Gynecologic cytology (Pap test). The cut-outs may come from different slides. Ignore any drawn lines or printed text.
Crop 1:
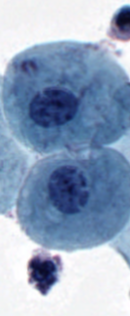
Seen here: squamous metaplasia (category: non-neoplastic finding).
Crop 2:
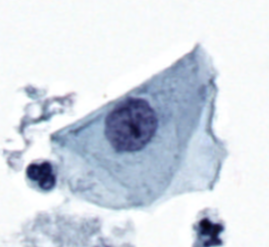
This shows ASC-US.
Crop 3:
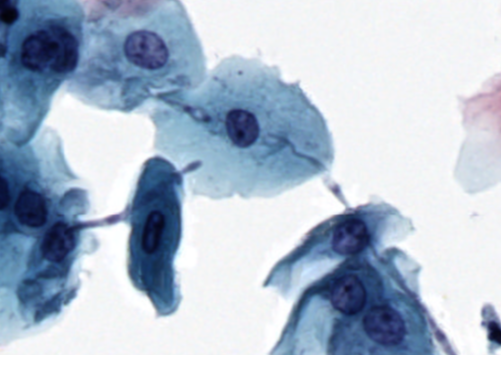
This shows Candida spp.
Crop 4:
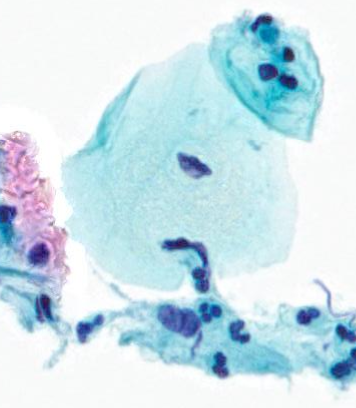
Intermediate squamous cell(s).
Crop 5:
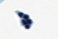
Polymorphonuclear neutrophil(s).